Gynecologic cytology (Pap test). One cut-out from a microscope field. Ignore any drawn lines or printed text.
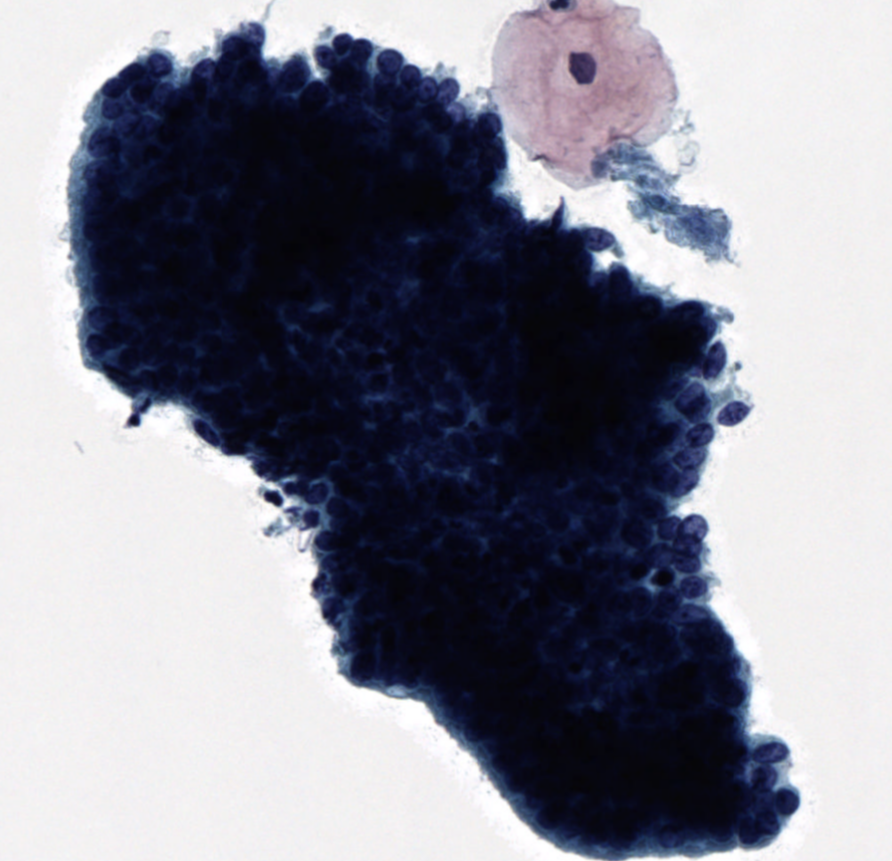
Endocervical cell(s).